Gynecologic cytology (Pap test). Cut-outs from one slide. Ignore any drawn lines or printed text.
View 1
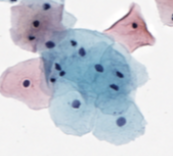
Read as intermediate squamous cell(s).
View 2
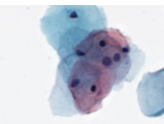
Interpretation: intermediate squamous cell(s).
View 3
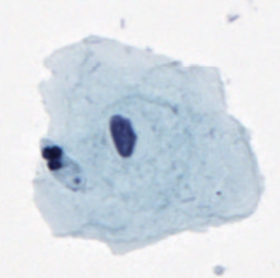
Seen here: intermediate squamous cell(s) (category: normal cellular component).
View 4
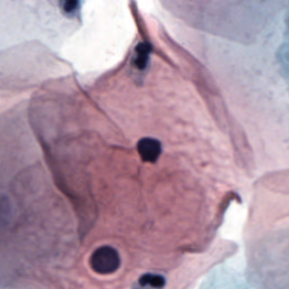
Read as superficial squamous cell(s).
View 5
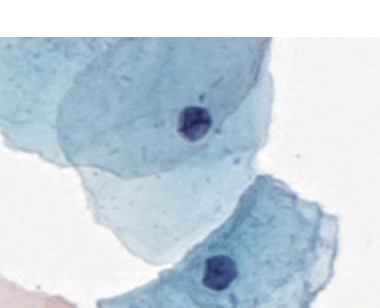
Seen here: intermediate squamous cell(s) (category: normal cellular component).
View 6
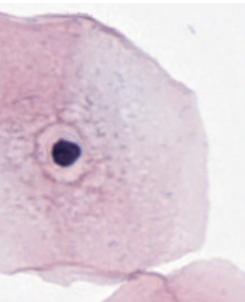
Superficial squamous cell(s).
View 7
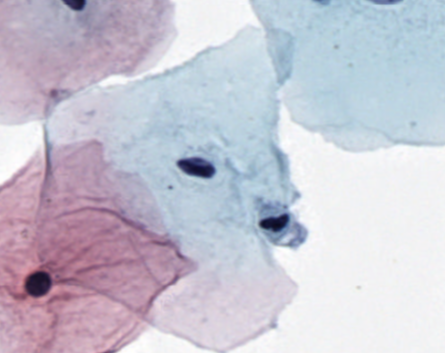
Read as superficial squamous cell(s).
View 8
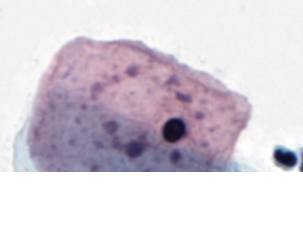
Superficial squamous cell(s). Category: normal cellular component.